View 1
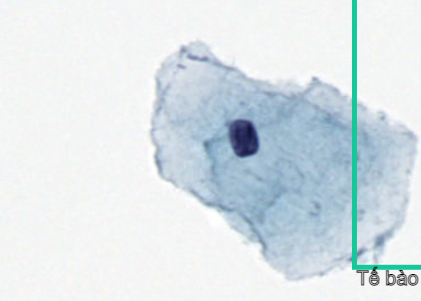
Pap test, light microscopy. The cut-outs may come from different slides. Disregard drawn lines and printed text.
Read as intermediate squamous cell(s).
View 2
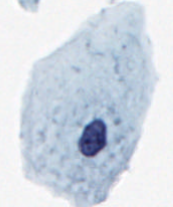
Read as intermediate squamous cell(s).
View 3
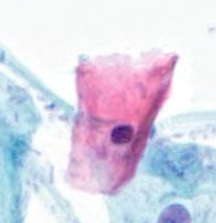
The finding here is superficial squamous cell(s).
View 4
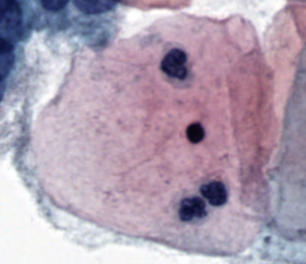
The finding here is superficial squamous cell(s).
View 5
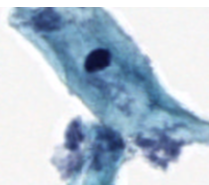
Read as superficial squamous cell(s).
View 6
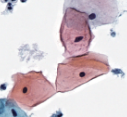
Superficial squamous cell(s).
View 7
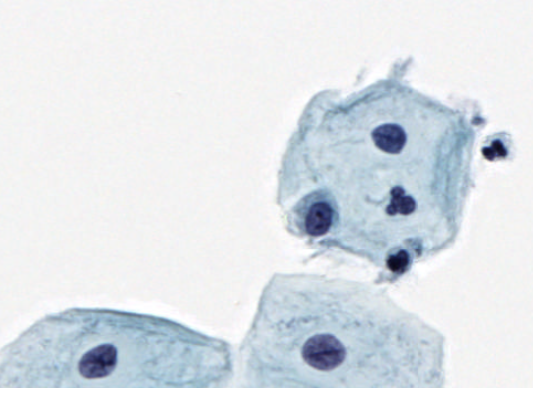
Intermediate squamous cell(s).
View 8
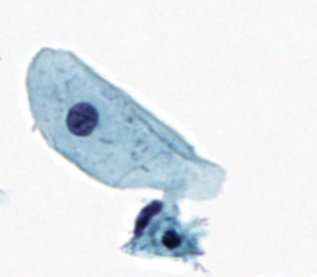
Seen here: intermediate squamous cell(s) (category: normal cellular component).